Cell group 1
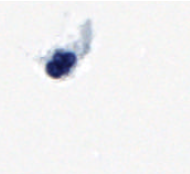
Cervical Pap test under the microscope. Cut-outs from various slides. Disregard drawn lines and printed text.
{"finding": "neutrophil(s)"}
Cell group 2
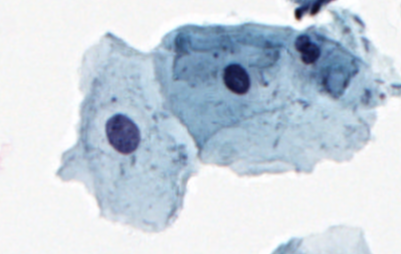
{"finding": "intermediate squamous cell(s)", "category": "normal cellular component"}
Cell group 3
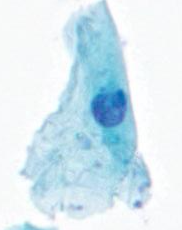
{"finding": "intermediate squamous cell(s)", "category": "normal cellular component"}
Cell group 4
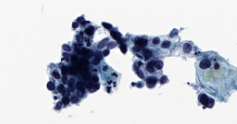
{"finding": "HSIL", "category": "epithelial cell abnormality, squamous"}